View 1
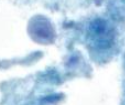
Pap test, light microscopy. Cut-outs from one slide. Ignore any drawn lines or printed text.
{"finding": "Trichomonas vaginalis", "category": "organism"}
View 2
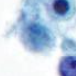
{"finding": "Trichomonas vaginalis", "category": "organism"}
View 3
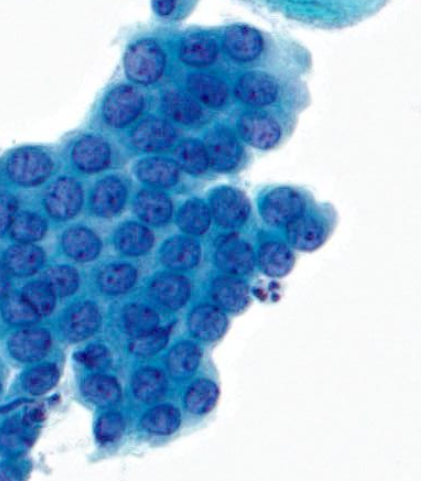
{"finding": "endocervical cell(s)", "category": "normal cellular component"}
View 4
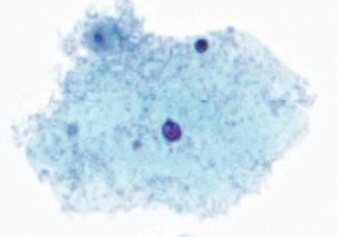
{"finding": "Gardnerella vaginalis", "category": "organism"}
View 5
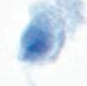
{"finding": "Trichomonas vaginalis", "category": "organism"}